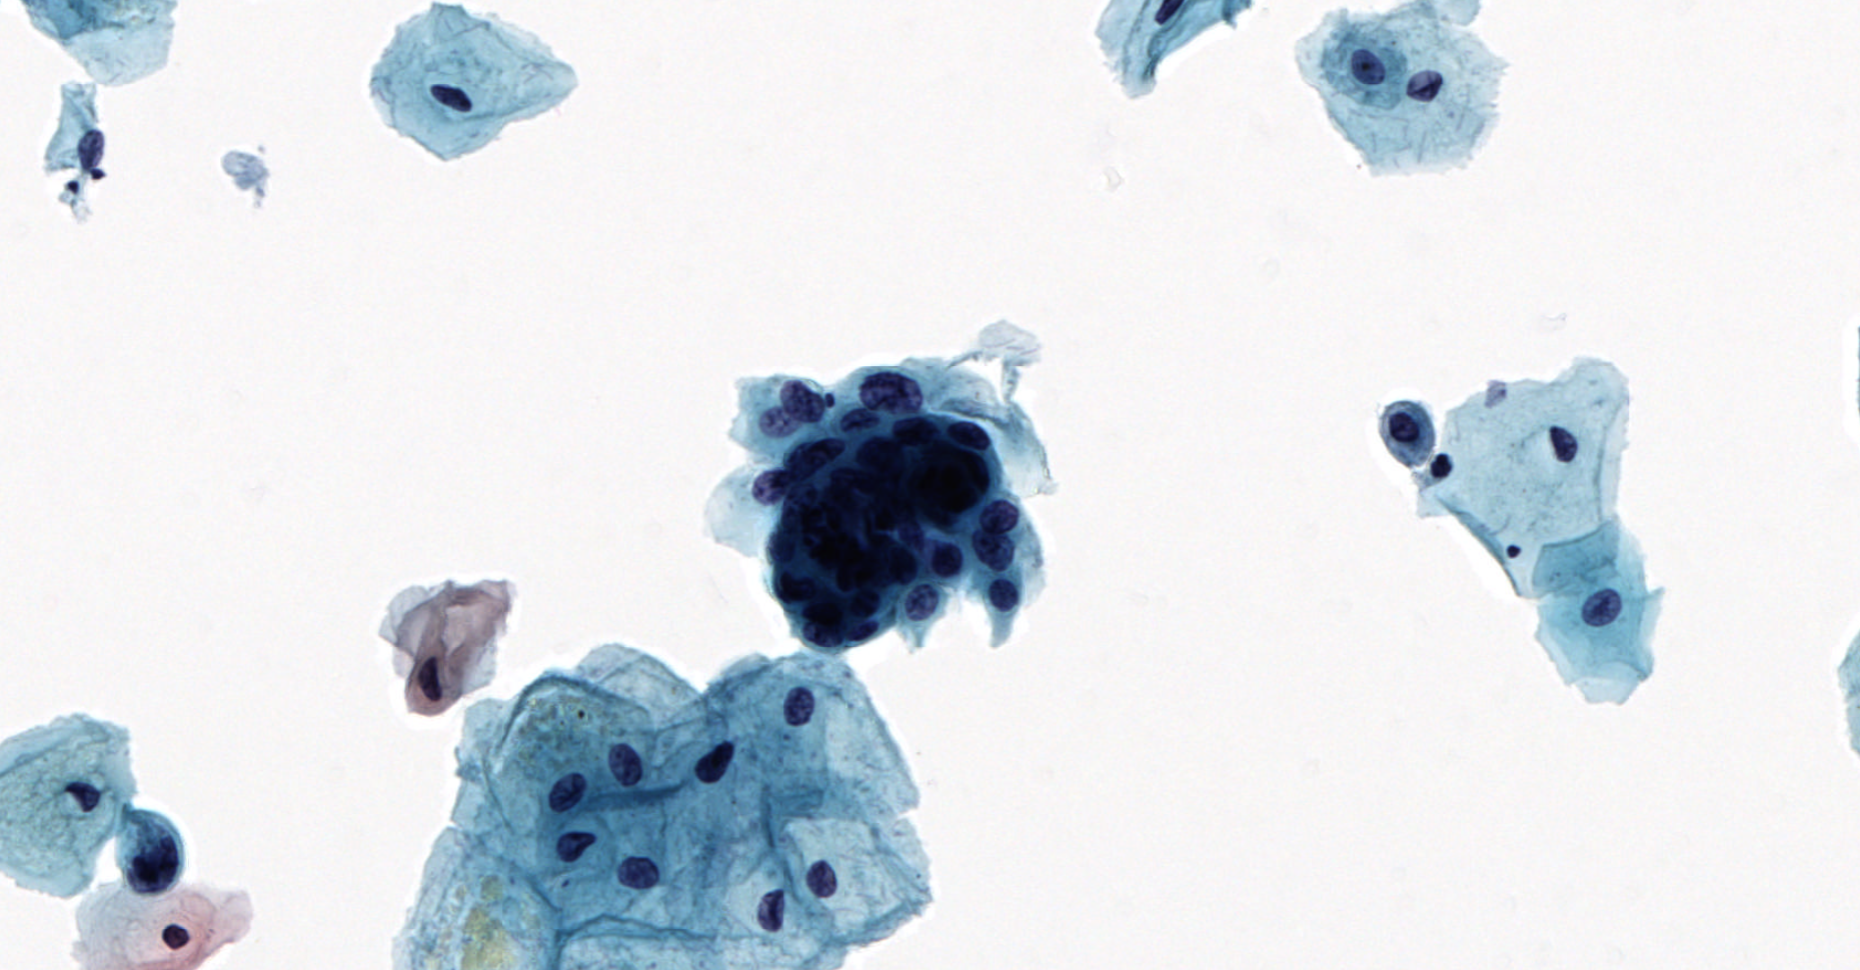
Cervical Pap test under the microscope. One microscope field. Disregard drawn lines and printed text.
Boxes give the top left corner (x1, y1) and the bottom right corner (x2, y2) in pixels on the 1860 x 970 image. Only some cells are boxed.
- x1=65, y1=843, x2=284, y2=970: intermediate squamous cell(s)
- x1=319, y1=0, x2=638, y2=184: intermediate squamous cell(s)
- x1=405, y1=704, x2=683, y2=932: intermediate squamous cell(s)
- x1=698, y1=359, x2=1123, y2=659: high-grade squamous intraepithelial lesion (HSIL)
- x1=1278, y1=0, x2=1556, y2=189: intermediate squamous cell(s)
- x1=1358, y1=381, x2=1492, y2=481: squamous metaplasia
- x1=1508, y1=495, x2=1670, y2=711: intermediate squamous cell(s)